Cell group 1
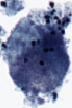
Gynecologic cytology (Pap test).
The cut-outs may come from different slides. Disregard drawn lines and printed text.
Finding: shift in flora suggestive of bacterial vaginosis
Category: organism
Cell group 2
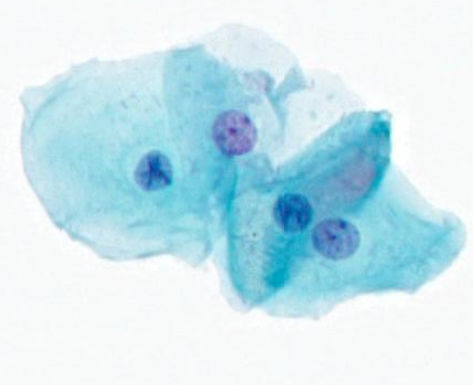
Finding: intermediate squamous cell(s)
Category: normal cellular component
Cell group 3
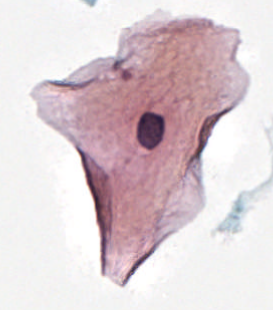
Finding: superficial squamous cell(s)
Category: normal cellular component
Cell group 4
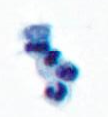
Finding: neutrophil(s)
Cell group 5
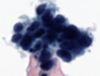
Finding: HSIL
Category: epithelial cell abnormality, squamous